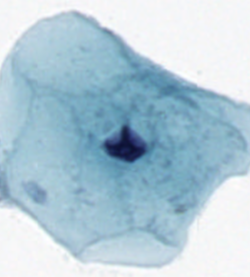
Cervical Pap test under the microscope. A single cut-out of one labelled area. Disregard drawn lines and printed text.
Finding: superficial squamous cell(s)
Category: normal cellular component